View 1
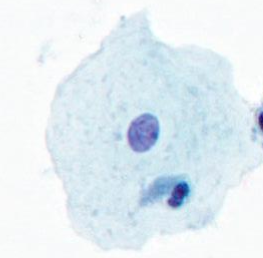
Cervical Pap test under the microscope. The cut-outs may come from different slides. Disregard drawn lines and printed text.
This shows intermediate squamous cell(s).
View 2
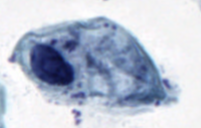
The finding here is atypical squamous cells of undetermined significance (ASC-US).